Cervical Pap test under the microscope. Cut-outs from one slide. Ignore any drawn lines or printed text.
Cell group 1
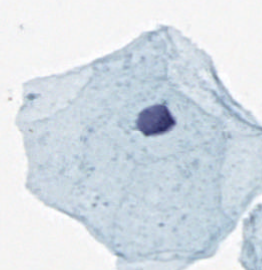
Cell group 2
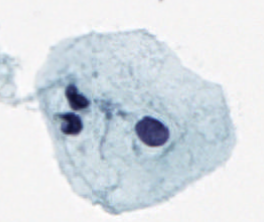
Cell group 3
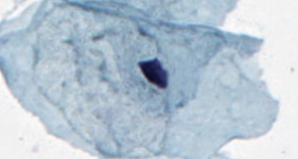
{"cell_group_1": "intermediate squamous cell(s)", "cell_group_2": "intermediate squamous cell(s)", "cell_group_3": "superficial squamous cell(s)"}